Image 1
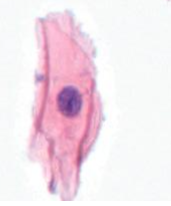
Papanicolaou-stained cervical cytology.
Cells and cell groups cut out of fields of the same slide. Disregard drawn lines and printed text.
{"finding": "superficial squamous cell(s)", "category": "normal cellular component"}
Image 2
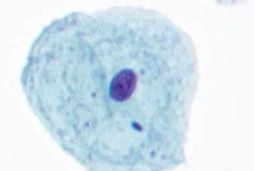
{"finding": "intermediate squamous cell(s)", "category": "normal cellular component"}